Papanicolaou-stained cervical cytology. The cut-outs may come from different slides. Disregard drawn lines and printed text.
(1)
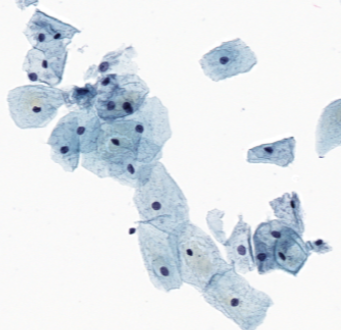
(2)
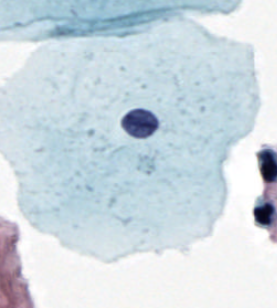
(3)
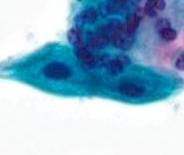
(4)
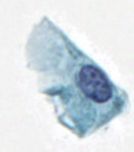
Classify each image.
Image 1: intermediate squamous cell(s)
Image 2: intermediate squamous cell(s)
Image 3: squamous metaplasia
Image 4: intermediate squamous cell(s)